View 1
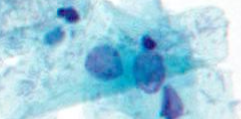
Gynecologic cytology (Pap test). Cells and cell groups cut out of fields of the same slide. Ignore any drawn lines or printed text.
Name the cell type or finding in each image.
The finding here is intermediate squamous cell(s).
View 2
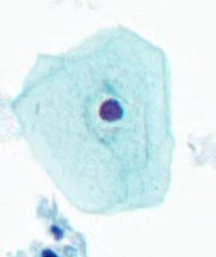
Interpretation: superficial squamous cell(s).
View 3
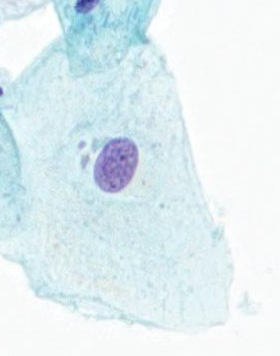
Intermediate squamous cell(s).